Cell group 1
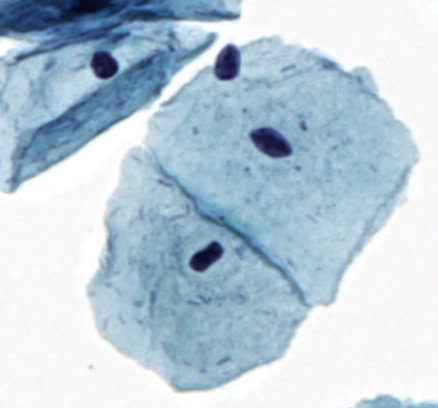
Cervical cytology, Papanicolaou stain.
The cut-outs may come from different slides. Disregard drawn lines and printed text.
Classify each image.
Read as superficial squamous cell(s).
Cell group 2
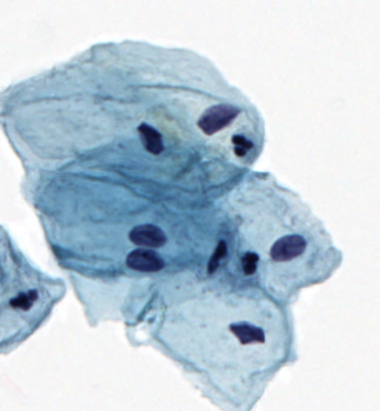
Read as intermediate squamous cell(s).
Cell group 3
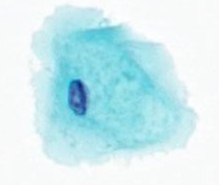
Seen here: intermediate squamous cell(s) (category: normal cellular component).
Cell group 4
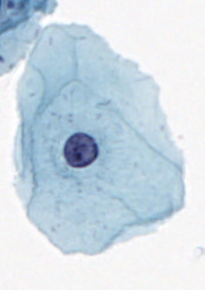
Intermediate squamous cell(s).
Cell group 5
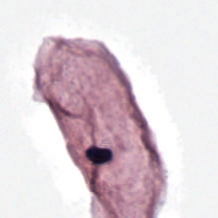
Interpretation: superficial squamous cell(s).